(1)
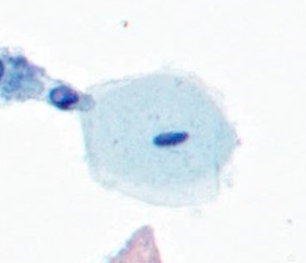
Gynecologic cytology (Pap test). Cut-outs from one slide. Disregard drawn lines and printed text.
The finding here is superficial squamous cell(s).
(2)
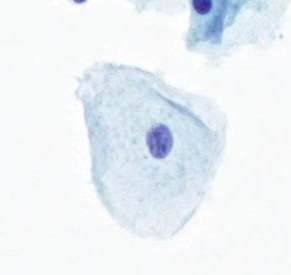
Interpretation: intermediate squamous cell(s).
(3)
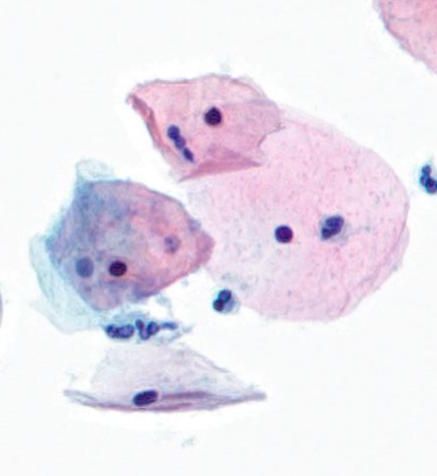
Interpretation: superficial squamous cell(s).
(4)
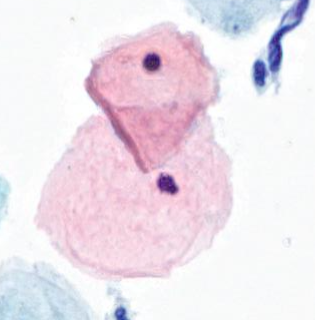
Superficial squamous cell(s). Category: normal cellular component.